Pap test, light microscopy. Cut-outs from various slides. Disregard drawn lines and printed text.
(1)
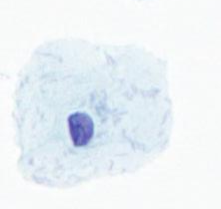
This shows ASC-US.
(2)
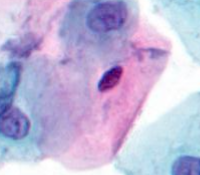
Seen here: LSIL (category: epithelial cell abnormality, squamous).
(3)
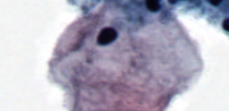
Read as superficial squamous cell(s).